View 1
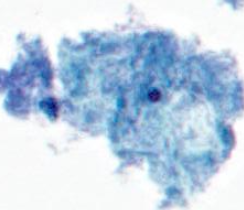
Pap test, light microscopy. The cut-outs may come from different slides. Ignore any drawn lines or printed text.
Gardnerella vaginalis (shift in flora suggestive of bacterial vaginosis). Category: organism.
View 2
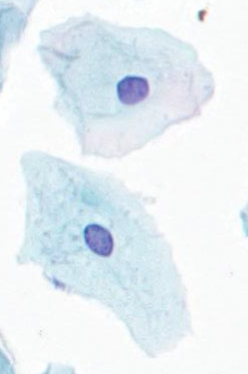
Intermediate squamous cell(s).
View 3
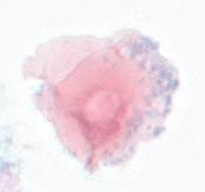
Interpretation: keratotic change.
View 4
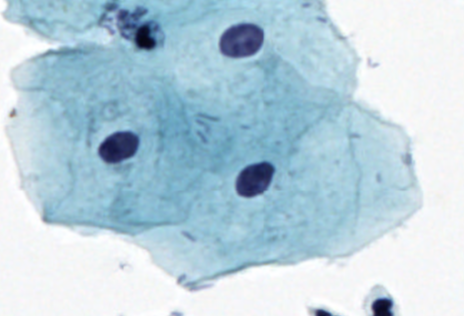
The finding here is intermediate squamous cell(s).
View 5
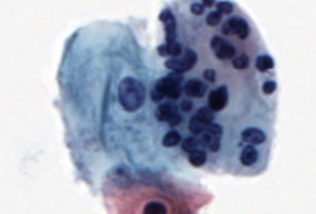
This shows intermediate squamous cell(s).